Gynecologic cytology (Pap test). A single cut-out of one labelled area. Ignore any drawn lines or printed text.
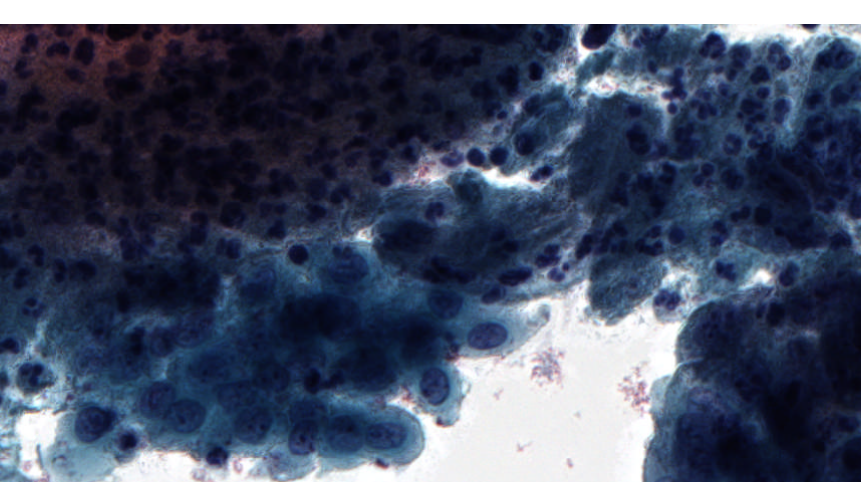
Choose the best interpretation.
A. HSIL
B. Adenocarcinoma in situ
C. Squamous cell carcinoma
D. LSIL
A. HSIL